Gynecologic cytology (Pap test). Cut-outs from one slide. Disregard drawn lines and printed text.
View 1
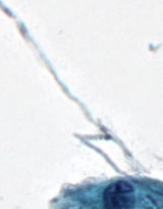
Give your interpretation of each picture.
Seen here: Candida spp. (category: organism).
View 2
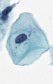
Read as intermediate squamous cell(s).
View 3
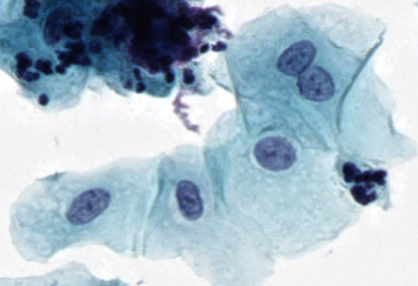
Read as intermediate squamous cell(s).
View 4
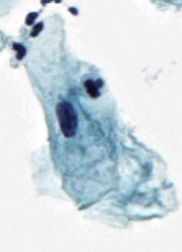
Interpretation: intermediate squamous cell(s).